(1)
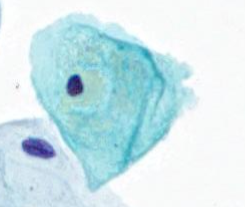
Papanicolaou-stained cervical cytology.
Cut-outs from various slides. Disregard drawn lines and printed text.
{"finding": "superficial squamous cell(s)", "category": "normal cellular component"}
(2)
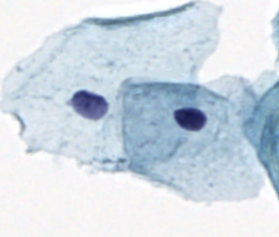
{"finding": "intermediate squamous cell(s)", "category": "normal cellular component"}
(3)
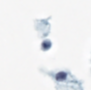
{"finding": "Trichomonas vaginalis", "category": "organism"}
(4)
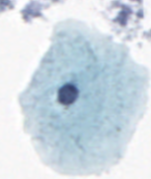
{"finding": "superficial squamous cell(s)", "category": "normal cellular component"}
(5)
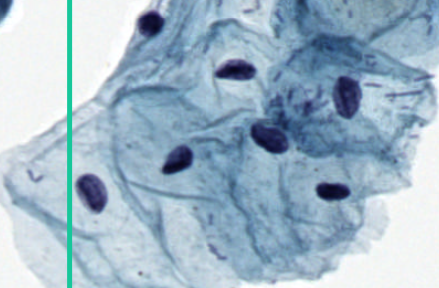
{"finding": "intermediate squamous cell(s)", "category": "normal cellular component"}